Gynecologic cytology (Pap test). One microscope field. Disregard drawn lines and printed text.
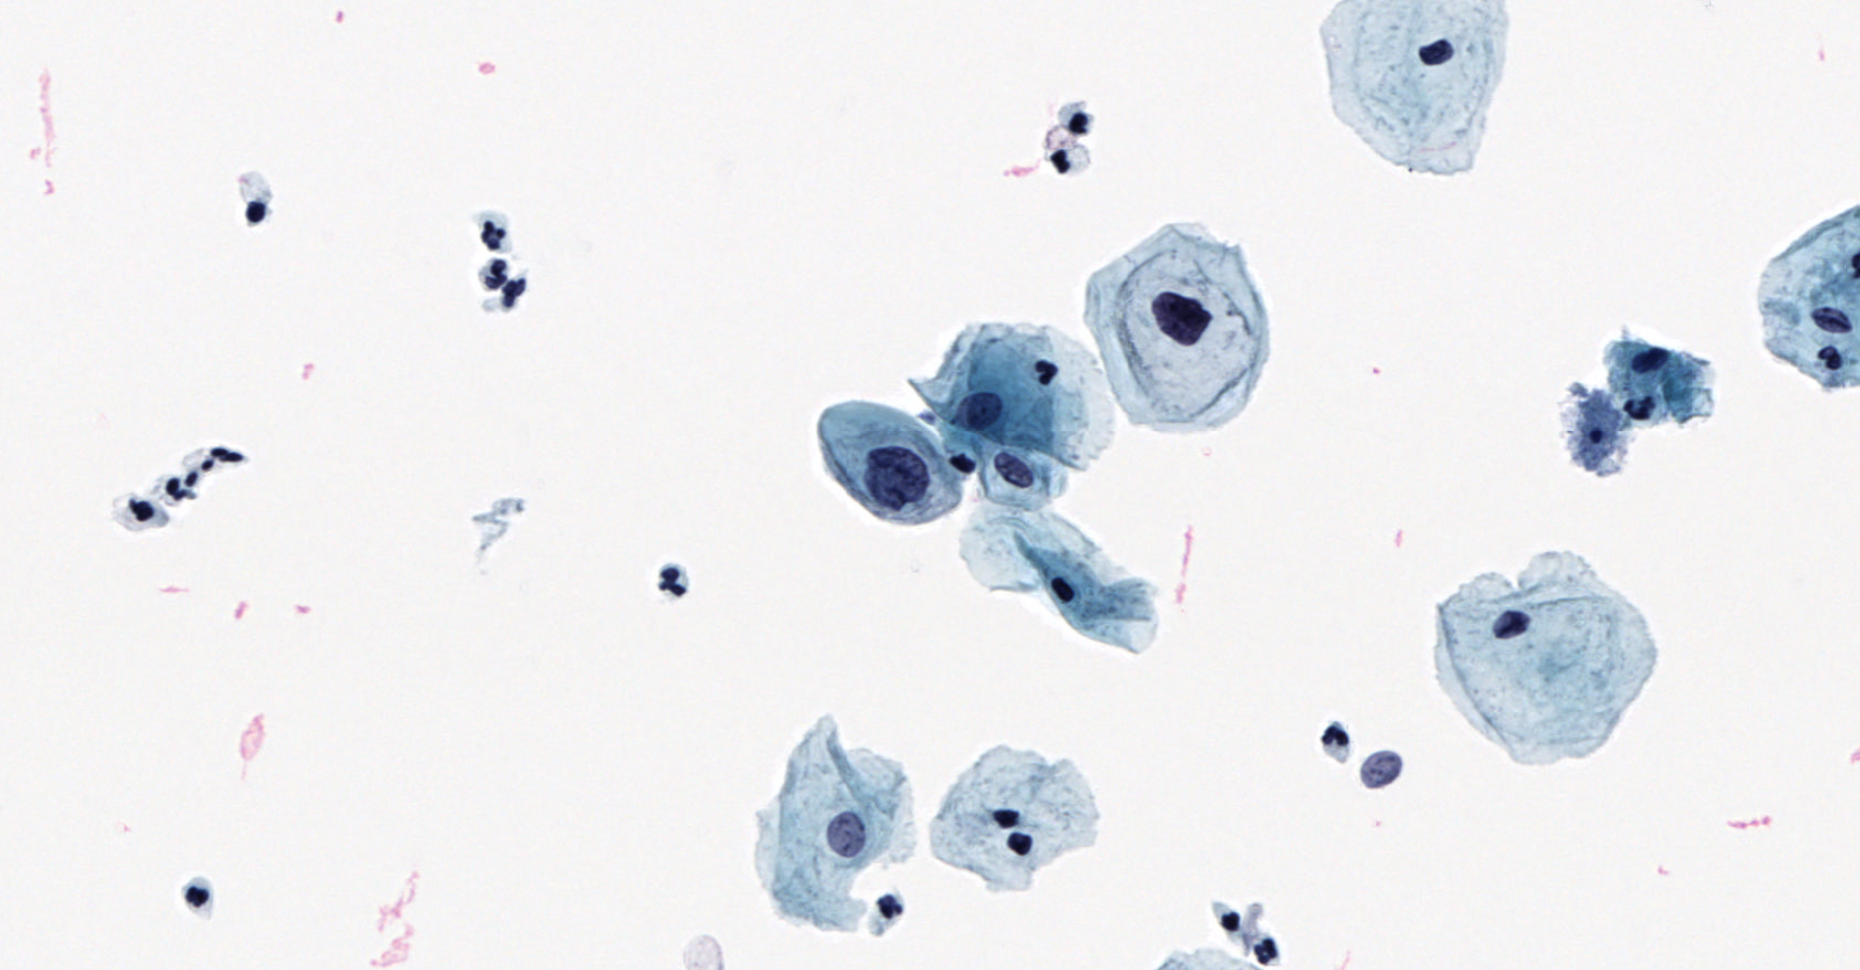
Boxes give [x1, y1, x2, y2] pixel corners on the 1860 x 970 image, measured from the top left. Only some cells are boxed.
1. Intermediate squamous cell(s): [680, 709, 1047, 970]
2. Atypical squamous cells, cannot exclude HSIL (ASC-H): [776, 383, 994, 547]
3. ASC-US: [1071, 193, 1322, 442]
4. Intermediate squamous cell(s): [1399, 547, 1718, 810]